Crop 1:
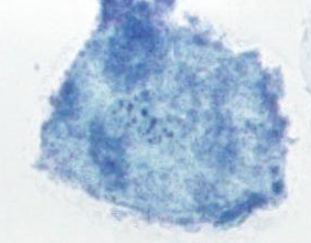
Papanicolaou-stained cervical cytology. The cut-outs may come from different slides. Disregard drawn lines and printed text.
Seen here: Gardnerella vaginalis (shift in flora suggestive of bacterial vaginosis) (category: organism).
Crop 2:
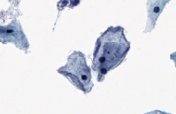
The finding here is Gardnerella vaginalis (shift in flora suggestive of bacterial vaginosis).
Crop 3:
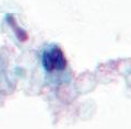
The finding here is neutrophil(s).
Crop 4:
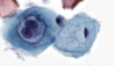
LSIL. Category: epithelial cell abnormality, squamous.
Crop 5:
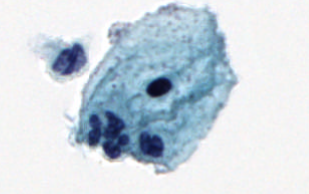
This shows intermediate squamous cell(s).